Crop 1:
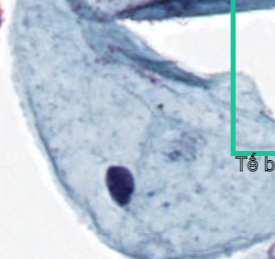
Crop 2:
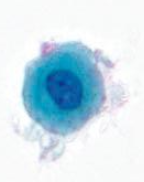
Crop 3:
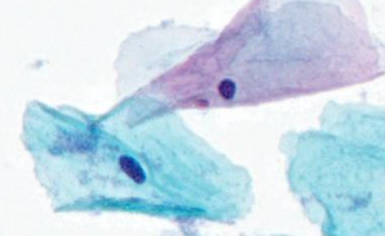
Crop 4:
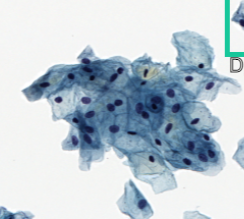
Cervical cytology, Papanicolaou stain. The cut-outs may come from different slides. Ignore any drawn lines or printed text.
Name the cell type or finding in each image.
Crop 1: intermediate squamous cell(s)
Crop 2: squamous metaplasia
Crop 3: superficial squamous cell(s)
Crop 4: intermediate squamous cell(s)